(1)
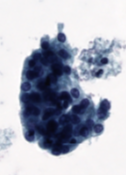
Pap test, light microscopy.
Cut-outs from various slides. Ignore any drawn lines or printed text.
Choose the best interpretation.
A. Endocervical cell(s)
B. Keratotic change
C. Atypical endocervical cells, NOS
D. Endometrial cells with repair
A. Endocervical cell(s)
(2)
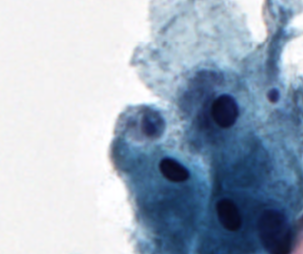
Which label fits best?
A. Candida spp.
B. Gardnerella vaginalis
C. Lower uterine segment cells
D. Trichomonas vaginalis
D. Trichomonas vaginalis
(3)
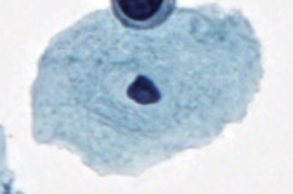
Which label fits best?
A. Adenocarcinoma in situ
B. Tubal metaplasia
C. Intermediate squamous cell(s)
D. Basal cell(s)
C. Intermediate squamous cell(s)